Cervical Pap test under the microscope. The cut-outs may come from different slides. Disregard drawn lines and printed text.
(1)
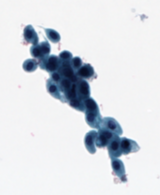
The finding here is parabasal cell(s).
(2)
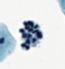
Read as polymorphonuclear neutrophil(s).
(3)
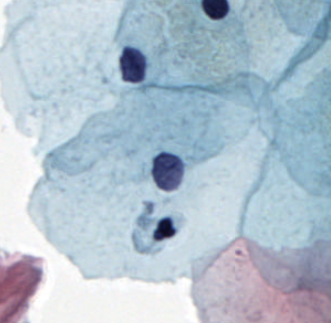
Intermediate squamous cell(s).
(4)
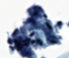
Read as polymorphonuclear neutrophil(s).